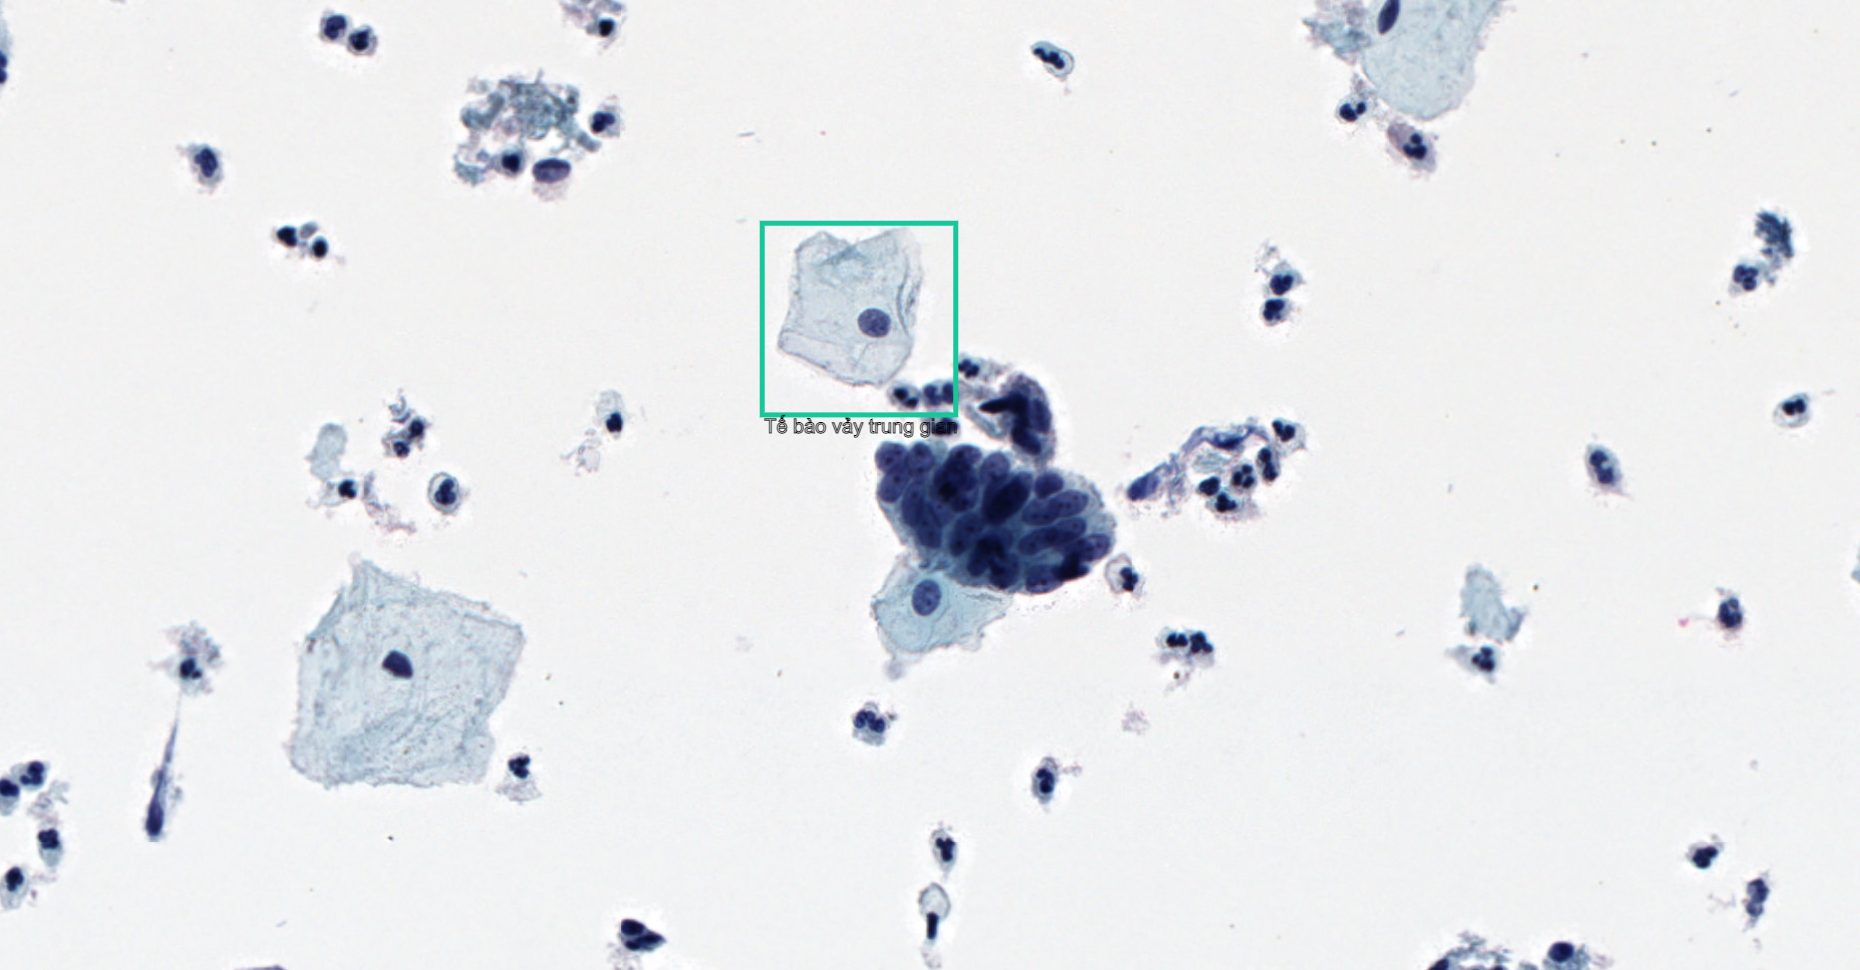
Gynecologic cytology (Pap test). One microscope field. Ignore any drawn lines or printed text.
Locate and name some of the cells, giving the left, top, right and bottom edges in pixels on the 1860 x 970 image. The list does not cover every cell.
1. Polymorphonuclear neutrophil(s): left=0, top=750, right=122, bottom=898
2. Polymorphonuclear neutrophil(s): left=163, top=116, right=236, bottom=217
3. Intermediate squamous cell(s): left=245, top=535, right=570, bottom=807
4. Polymorphonuclear neutrophil(s): left=292, top=0, right=394, bottom=91
5. Polymorphonuclear neutrophil(s): left=418, top=451, right=491, bottom=534
6. Polymorphonuclear neutrophil(s): left=553, top=9, right=649, bottom=79
7. Polymorphonuclear neutrophil(s): left=581, top=343, right=659, bottom=463
8. Intermediate squamous cell(s): left=762, top=223, right=956, bottom=415
9. Intermediate squamous cell(s): left=835, top=557, right=1028, bottom=666
10. Polymorphonuclear neutrophil(s): left=835, top=683, right=927, bottom=804
11. Endocervical adenocarcinoma: left=868, top=446, right=1113, bottom=536
12. Polymorphonuclear neutrophil(s): left=1003, top=0, right=1094, bottom=104
13. Polymorphonuclear neutrophil(s): left=1144, top=619, right=1248, bottom=698
14. Polymorphonuclear neutrophil(s): left=1221, top=202, right=1318, bottom=329
15. Polymorphonuclear neutrophil(s): left=1377, top=56, right=1491, bottom=195
16. Polymorphonuclear neutrophil(s): left=1549, top=431, right=1651, bottom=548
17. Polymorphonuclear neutrophil(s): left=1650, top=831, right=1782, bottom=957
18. Polymorphonuclear neutrophil(s): left=1688, top=587, right=1767, bottom=683
19. Polymorphonuclear neutrophil(s): left=1756, top=377, right=1818, bottom=467